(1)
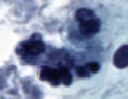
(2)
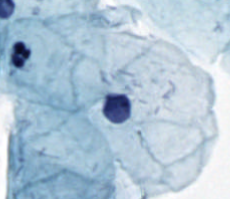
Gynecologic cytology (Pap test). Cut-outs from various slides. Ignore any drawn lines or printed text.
{"image_1": "neutrophil(s)", "image_2": "intermediate squamous cell(s)"}